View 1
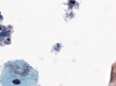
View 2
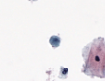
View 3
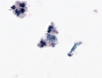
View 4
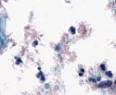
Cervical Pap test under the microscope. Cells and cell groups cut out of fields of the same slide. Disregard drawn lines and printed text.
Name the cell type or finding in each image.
View 1: Trichomonas vaginalis
View 2: Trichomonas vaginalis
View 3: Trichomonas vaginalis
View 4: Trichomonas vaginalis